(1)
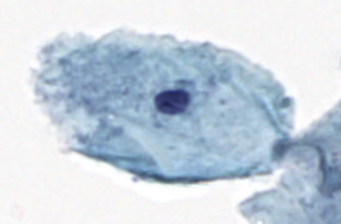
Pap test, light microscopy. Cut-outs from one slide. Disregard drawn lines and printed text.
Intermediate squamous cell(s). Category: normal cellular component.
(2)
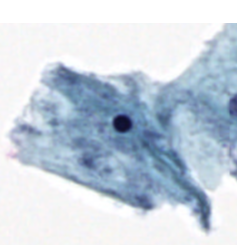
Gardnerella vaginalis. Category: organism.
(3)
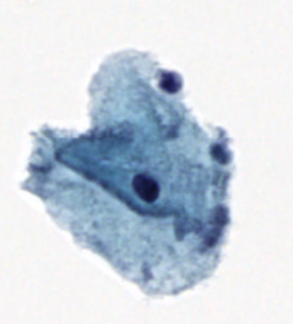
Intermediate squamous cell(s).
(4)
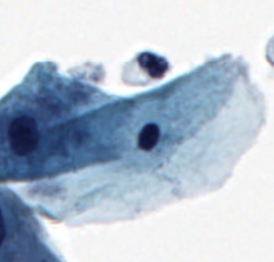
This shows superficial squamous cell(s).